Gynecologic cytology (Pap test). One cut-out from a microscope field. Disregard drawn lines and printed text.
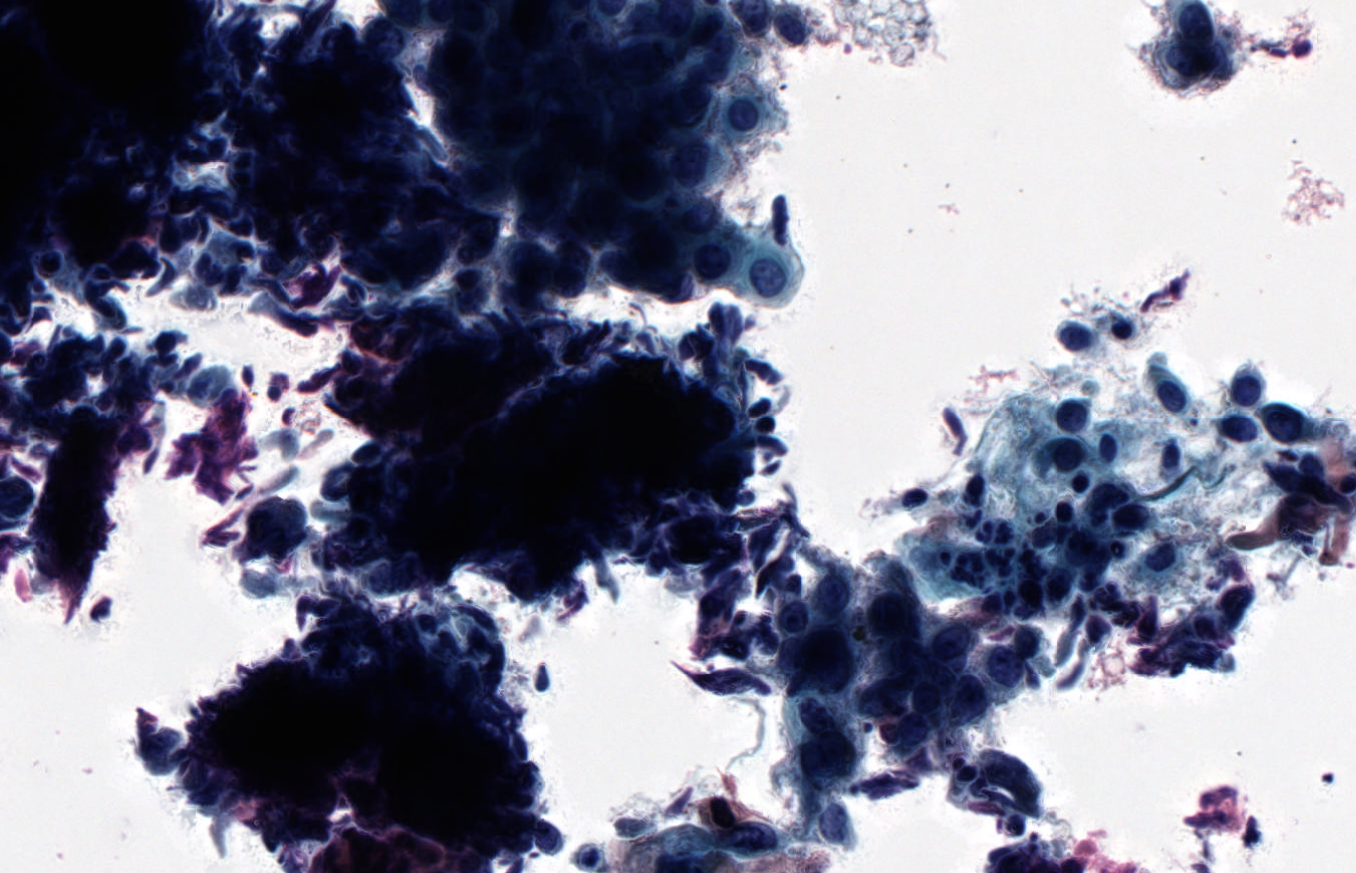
Interpretation: squamous cell carcinoma (SCC).